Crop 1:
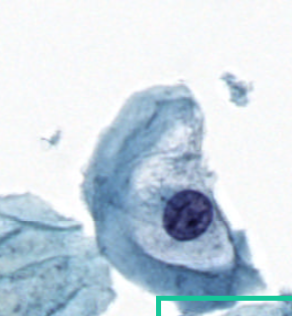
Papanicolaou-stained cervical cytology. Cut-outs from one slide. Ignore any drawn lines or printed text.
Finding: low-grade squamous intraepithelial lesion (LSIL)
Category: epithelial cell abnormality, squamous
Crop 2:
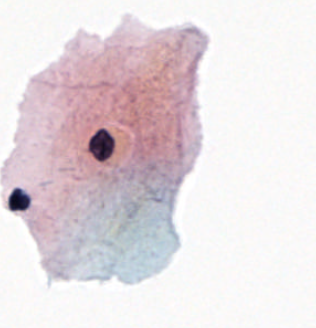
Finding: superficial squamous cell(s)
Category: normal cellular component
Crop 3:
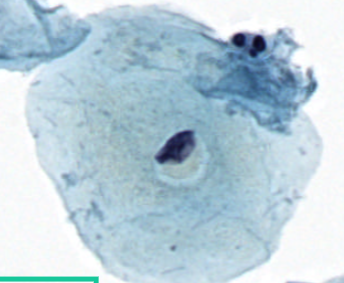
Finding: intermediate squamous cell(s)
Category: normal cellular component